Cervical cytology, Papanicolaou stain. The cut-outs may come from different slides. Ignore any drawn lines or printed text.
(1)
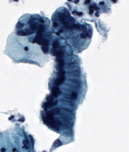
Endocervical glandular cell(s). Category: normal cellular component.
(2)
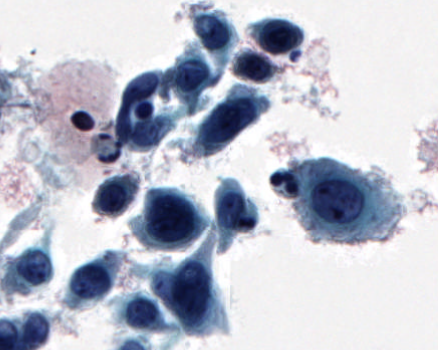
This shows squamous cell carcinoma (SCC).
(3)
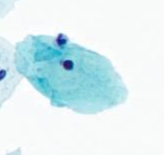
This shows superficial squamous cell(s).